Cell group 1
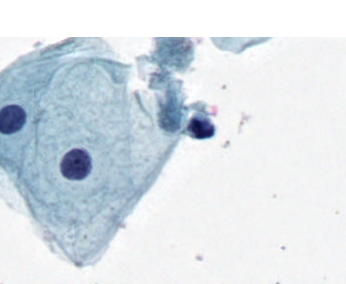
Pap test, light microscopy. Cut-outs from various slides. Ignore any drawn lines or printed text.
Read as intermediate squamous cell(s).
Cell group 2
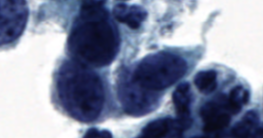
This shows HSIL.
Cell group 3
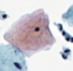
The finding here is superficial squamous cell(s).
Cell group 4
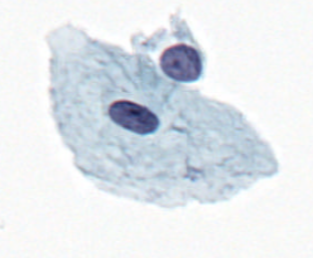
Interpretation: intermediate squamous cell(s).
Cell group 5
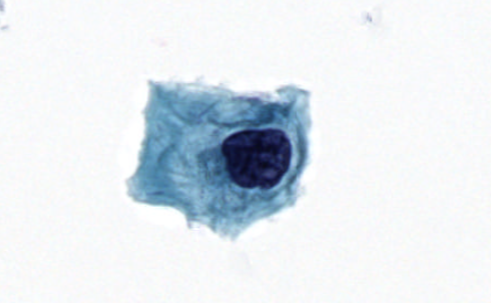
Low-grade squamous intraepithelial lesion (LSIL). Category: epithelial cell abnormality, squamous.
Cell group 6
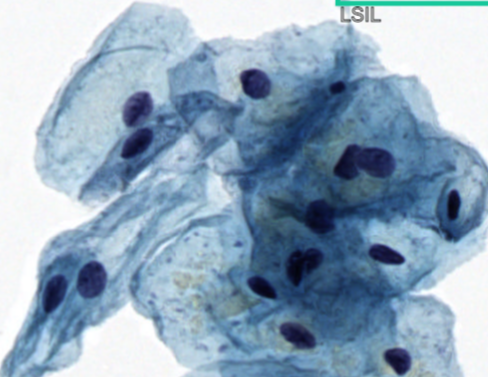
Intermediate squamous cell(s).
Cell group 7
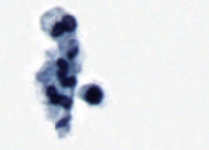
Read as polymorphonuclear neutrophil(s).
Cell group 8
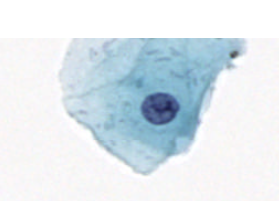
Intermediate squamous cell(s).